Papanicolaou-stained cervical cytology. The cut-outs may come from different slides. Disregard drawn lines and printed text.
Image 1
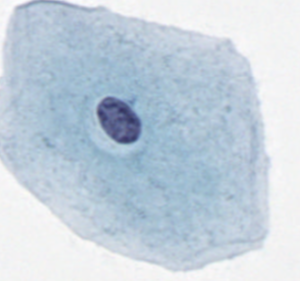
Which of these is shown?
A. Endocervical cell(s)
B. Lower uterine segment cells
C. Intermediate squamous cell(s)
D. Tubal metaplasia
C. Intermediate squamous cell(s)
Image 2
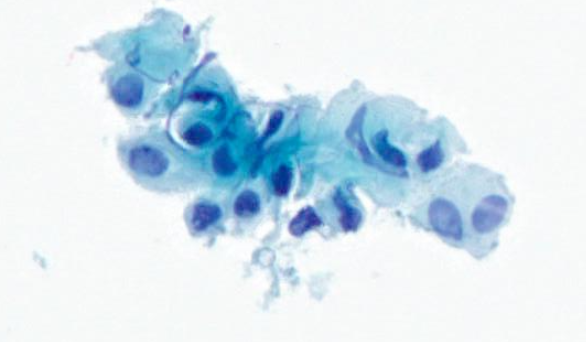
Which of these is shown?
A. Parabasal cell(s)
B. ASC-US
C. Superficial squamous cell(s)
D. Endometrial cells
A. Parabasal cell(s)
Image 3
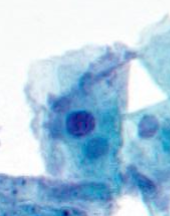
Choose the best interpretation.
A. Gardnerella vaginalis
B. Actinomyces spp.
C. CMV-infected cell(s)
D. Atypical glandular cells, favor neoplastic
A. Gardnerella vaginalis